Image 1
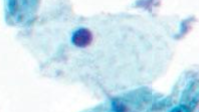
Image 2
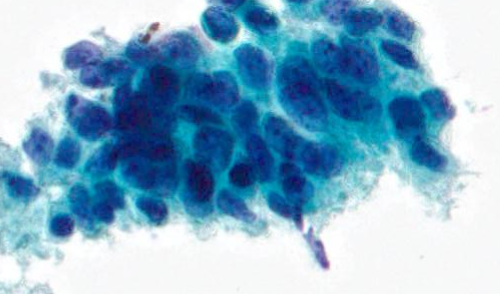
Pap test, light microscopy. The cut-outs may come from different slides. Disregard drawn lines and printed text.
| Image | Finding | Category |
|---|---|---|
| 1 | superficial squamous cell(s) | normal cellular component |
| 2 | HSIL | epithelial cell abnormality, squamous |